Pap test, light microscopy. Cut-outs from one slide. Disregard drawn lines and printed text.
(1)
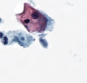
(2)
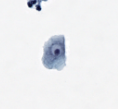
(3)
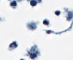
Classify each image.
Image 1: Trichomonas vaginalis
Image 2: squamous cell(s) with a perinuclear halo
Image 3: Trichomonas vaginalis